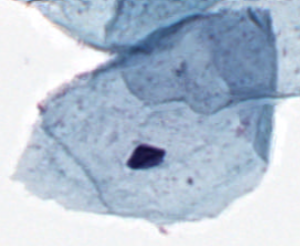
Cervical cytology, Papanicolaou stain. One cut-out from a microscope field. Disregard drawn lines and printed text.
Interpretation: intermediate squamous cell(s).